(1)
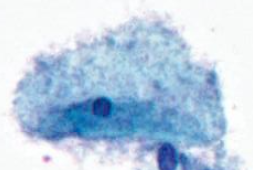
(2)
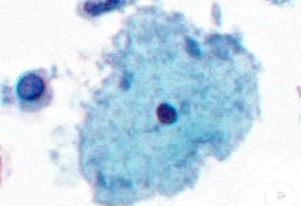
Papanicolaou-stained cervical cytology.
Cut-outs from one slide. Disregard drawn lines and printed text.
{"image_1": "Gardnerella vaginalis", "image_2": "Gardnerella vaginalis"}